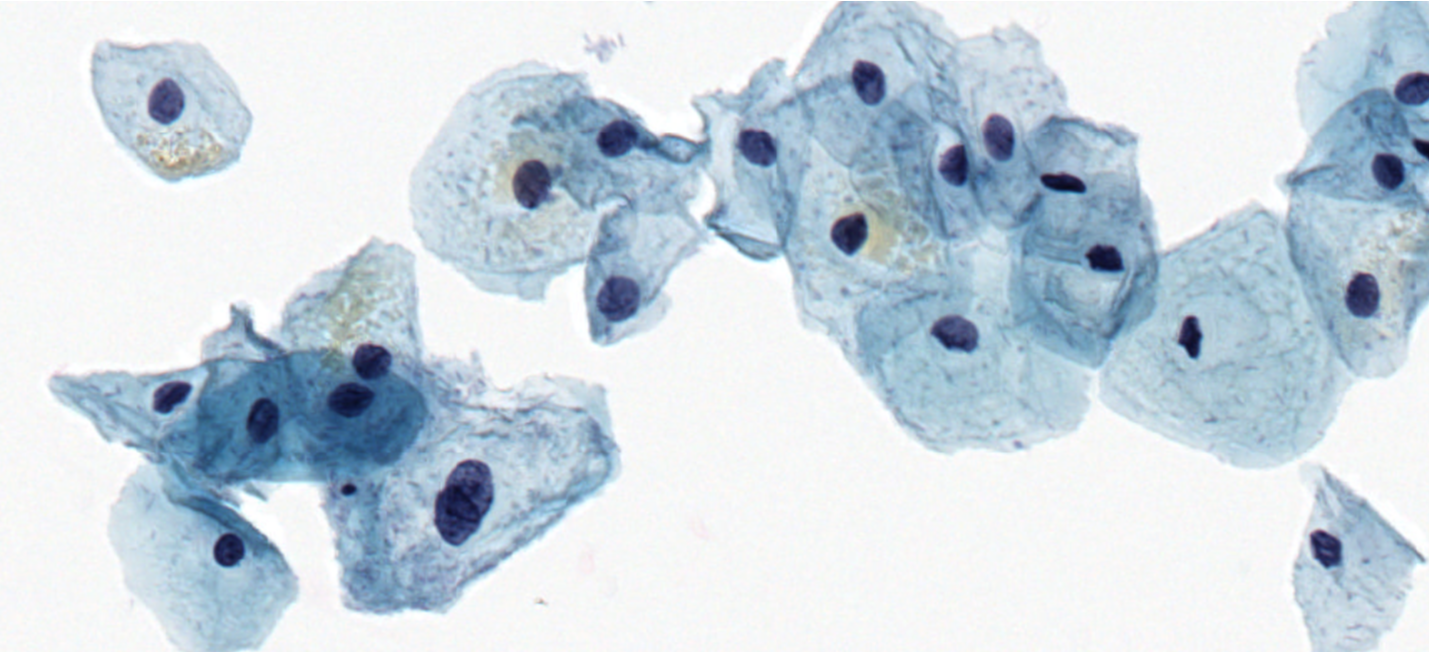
Cervical Pap test under the microscope.
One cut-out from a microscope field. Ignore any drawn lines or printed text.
{"finding": "intermediate squamous cell(s)", "category": "normal cellular component"}